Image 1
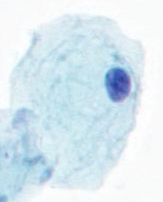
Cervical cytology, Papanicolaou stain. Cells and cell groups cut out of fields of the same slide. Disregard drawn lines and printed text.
The finding here is intermediate squamous cell(s).
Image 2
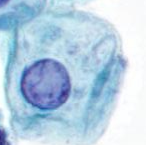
Read as atypical squamous cells of undetermined significance (ASC-US).
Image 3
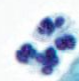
Read as neutrophil(s).
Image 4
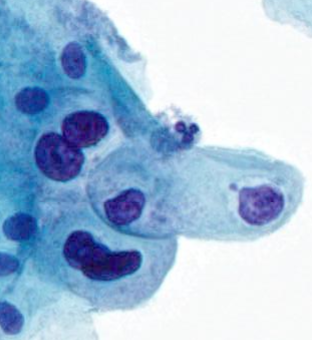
Interpretation: LSIL.
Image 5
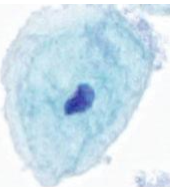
The finding here is intermediate squamous cell(s).
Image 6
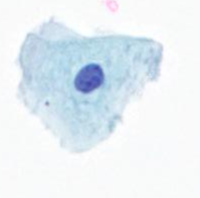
Intermediate squamous cell(s). Category: normal cellular component.
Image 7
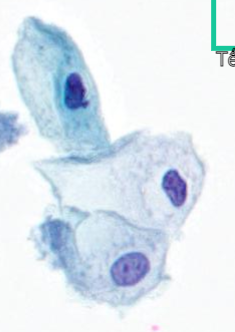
Interpretation: LSIL.
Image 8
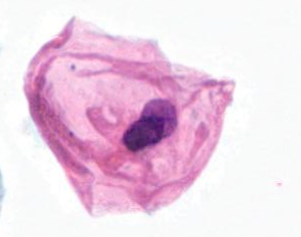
Atypical squamous cells of undetermined significance (ASC-US).